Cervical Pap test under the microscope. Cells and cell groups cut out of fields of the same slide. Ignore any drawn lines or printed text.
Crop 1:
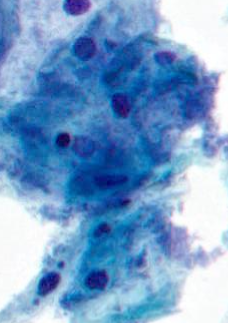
Seen here: Gardnerella vaginalis (shift in flora suggestive of bacterial vaginosis) (category: organism).
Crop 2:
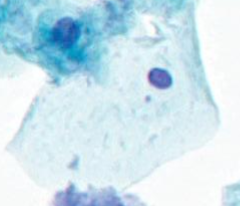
Intermediate squamous cell(s). Category: normal cellular component.
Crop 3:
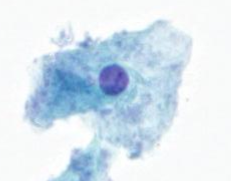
Read as Gardnerella vaginalis (shift in flora suggestive of bacterial vaginosis).
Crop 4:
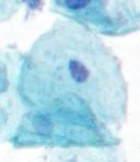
Intermediate squamous cell(s).
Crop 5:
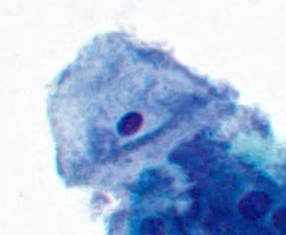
Read as Gardnerella vaginalis (shift in flora suggestive of bacterial vaginosis).
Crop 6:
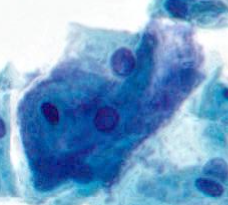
Interpretation: Gardnerella vaginalis (shift in flora suggestive of bacterial vaginosis).
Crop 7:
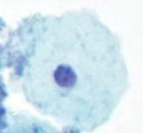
Intermediate squamous cell(s). Category: normal cellular component.
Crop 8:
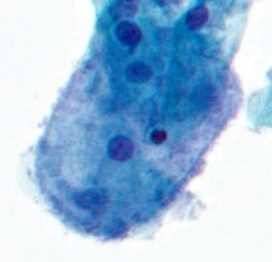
Gardnerella vaginalis (shift in flora suggestive of bacterial vaginosis).